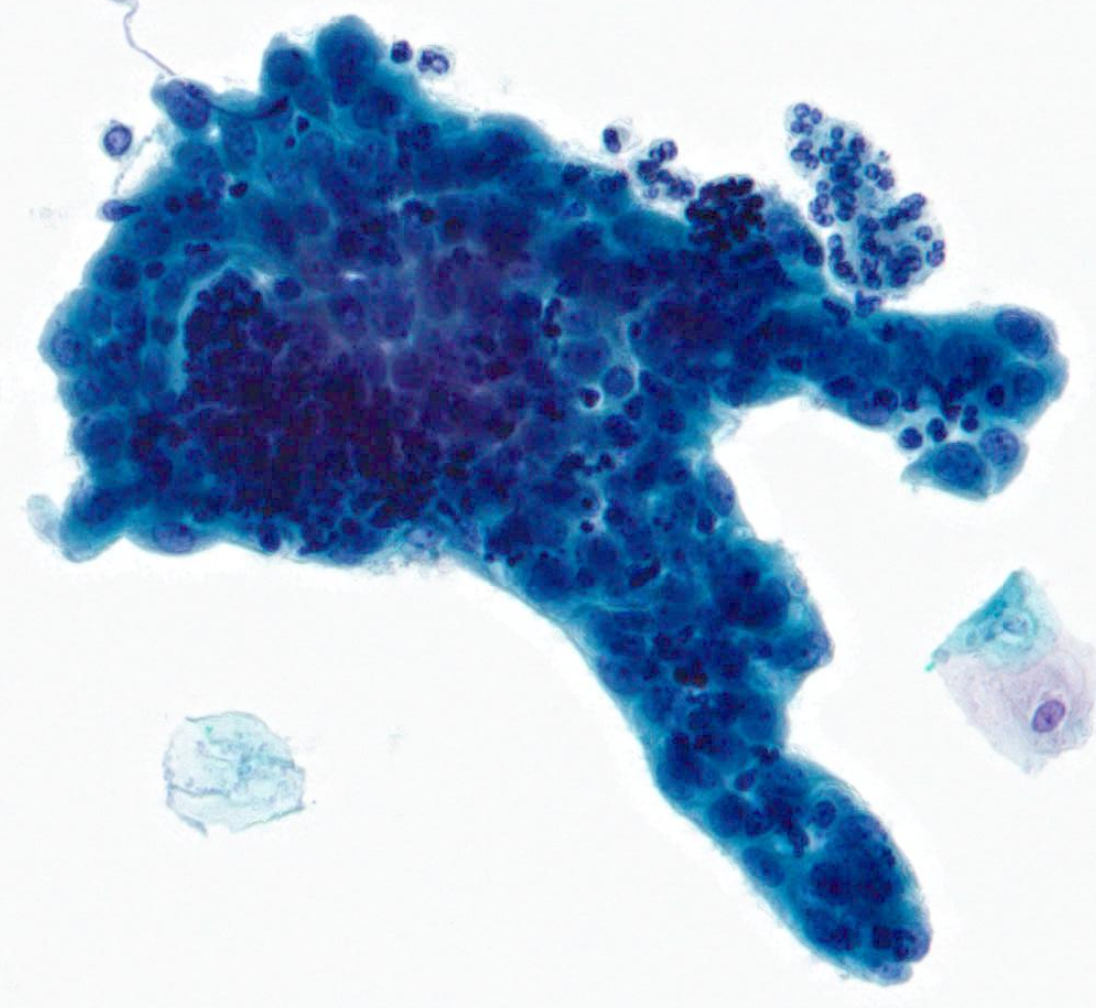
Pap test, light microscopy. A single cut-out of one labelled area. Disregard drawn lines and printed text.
Finding: squamous metaplasia
Category: non-neoplastic finding